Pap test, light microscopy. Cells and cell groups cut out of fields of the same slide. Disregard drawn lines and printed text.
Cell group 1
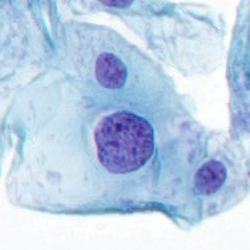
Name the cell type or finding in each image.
LSIL. Category: epithelial cell abnormality, squamous.
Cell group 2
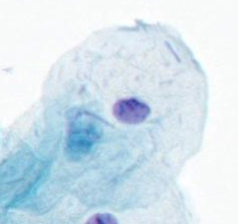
This shows ASC-US.
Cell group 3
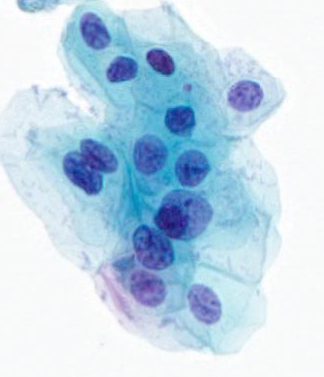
The finding here is LSIL.
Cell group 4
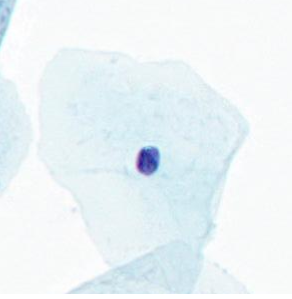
The finding here is ASC-US.
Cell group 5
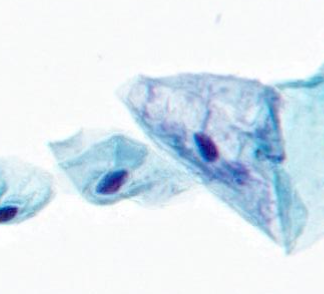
This shows ASC-US.
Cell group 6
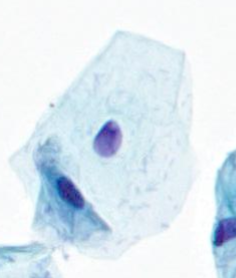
Interpretation: ASC-US.